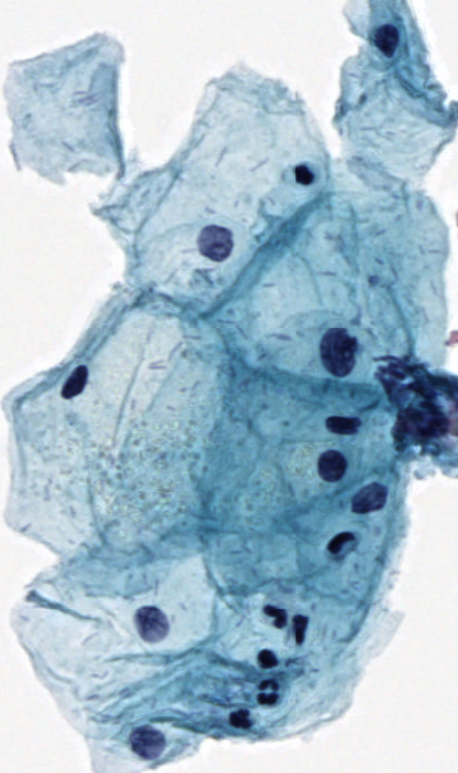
Gynecologic cytology (Pap test).
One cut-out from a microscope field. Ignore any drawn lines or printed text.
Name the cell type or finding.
Intermediate squamous cell(s). Category: normal cellular component.